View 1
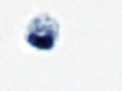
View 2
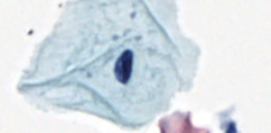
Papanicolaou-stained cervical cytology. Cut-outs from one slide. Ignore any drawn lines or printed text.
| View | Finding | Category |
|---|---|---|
| 1 | polymorphonuclear neutrophil(s) | - |
| 2 | intermediate squamous cell(s) | normal cellular component |